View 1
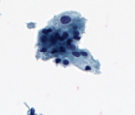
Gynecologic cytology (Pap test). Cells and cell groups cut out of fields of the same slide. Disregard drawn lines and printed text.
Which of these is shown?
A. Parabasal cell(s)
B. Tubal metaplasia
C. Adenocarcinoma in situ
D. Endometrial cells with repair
A. Parabasal cell(s)
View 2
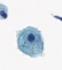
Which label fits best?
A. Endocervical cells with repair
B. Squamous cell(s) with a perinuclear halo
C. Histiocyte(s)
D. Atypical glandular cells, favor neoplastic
B. Squamous cell(s) with a perinuclear halo